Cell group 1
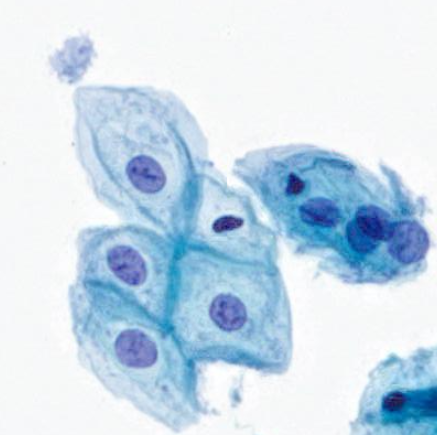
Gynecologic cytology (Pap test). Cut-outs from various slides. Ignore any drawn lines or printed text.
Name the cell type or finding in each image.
Seen here: intermediate squamous cell(s) (category: normal cellular component).
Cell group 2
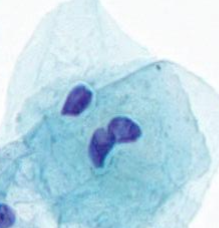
This shows superficial squamous cell(s).
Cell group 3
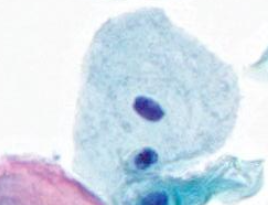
Interpretation: atypical squamous cells of undetermined significance (ASC-US).